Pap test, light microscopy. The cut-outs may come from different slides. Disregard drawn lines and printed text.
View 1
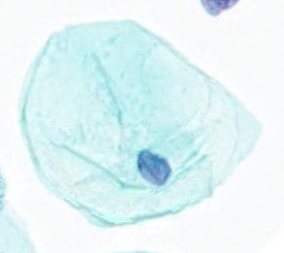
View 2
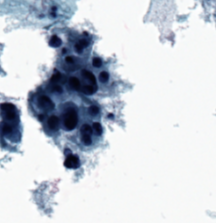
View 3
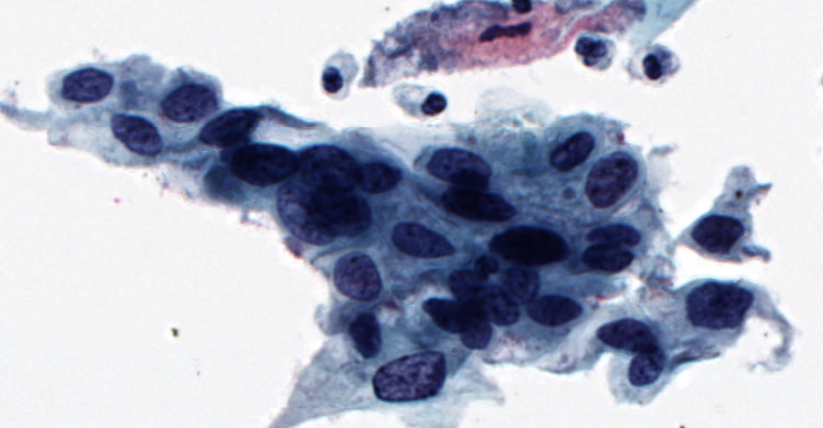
View 1: intermediate squamous cell(s)
View 2: atypical glandular cells, NOS
View 3: high-grade squamous intraepithelial lesion (HSIL)